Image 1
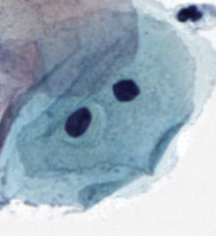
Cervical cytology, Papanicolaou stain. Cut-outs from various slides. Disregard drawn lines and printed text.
Interpretation: superficial squamous cell(s).
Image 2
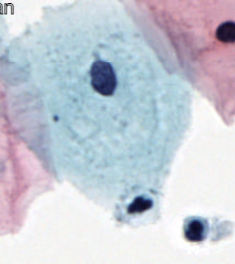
Interpretation: intermediate squamous cell(s).
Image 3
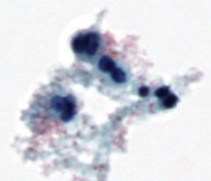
Interpretation: polymorphonuclear neutrophil(s).